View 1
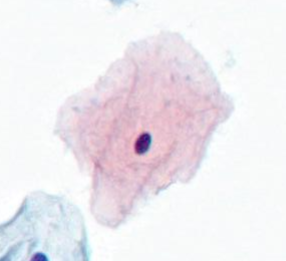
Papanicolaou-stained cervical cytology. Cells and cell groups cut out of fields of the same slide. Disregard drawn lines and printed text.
This shows superficial squamous cell(s).
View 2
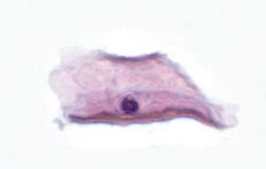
The finding here is superficial squamous cell(s).
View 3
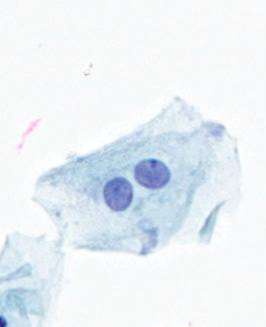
Intermediate squamous cell(s). Category: normal cellular component.